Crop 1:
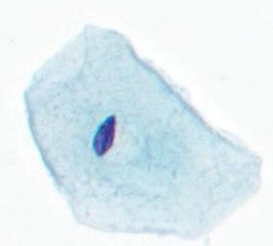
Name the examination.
Pap test, light microscopy.
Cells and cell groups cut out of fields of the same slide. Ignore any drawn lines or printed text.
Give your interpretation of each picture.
Seen here: superficial squamous cell(s) (category: normal cellular component).
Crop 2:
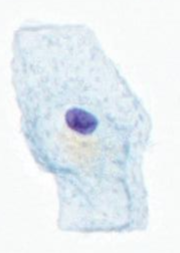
Seen here: intermediate squamous cell(s) (category: normal cellular component).
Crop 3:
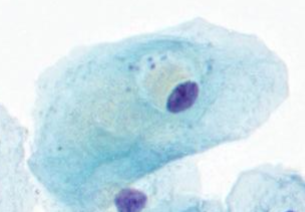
Intermediate squamous cell(s). Category: normal cellular component.
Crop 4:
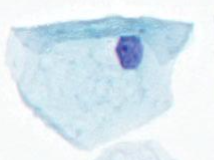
The finding here is intermediate squamous cell(s).
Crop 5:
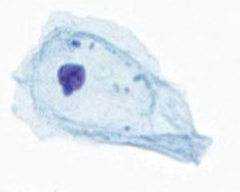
Seen here: intermediate squamous cell(s) (category: normal cellular component).